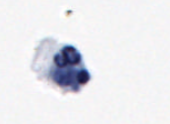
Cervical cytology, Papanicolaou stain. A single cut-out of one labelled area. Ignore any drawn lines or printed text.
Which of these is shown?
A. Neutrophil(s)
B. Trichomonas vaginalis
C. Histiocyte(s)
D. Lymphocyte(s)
A. Neutrophil(s)